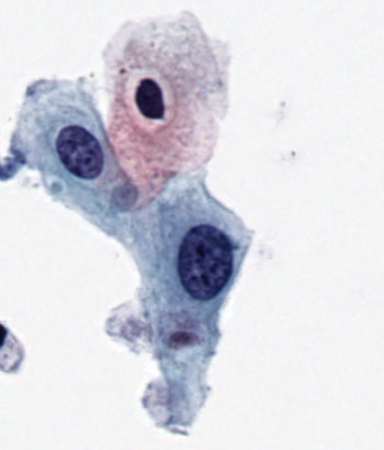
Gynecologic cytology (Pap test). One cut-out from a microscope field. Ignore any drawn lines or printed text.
Seen here: LSIL (category: epithelial cell abnormality, squamous).